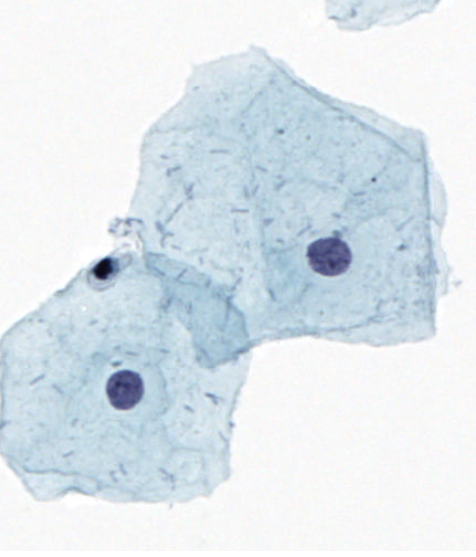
Papanicolaou-stained cervical cytology.
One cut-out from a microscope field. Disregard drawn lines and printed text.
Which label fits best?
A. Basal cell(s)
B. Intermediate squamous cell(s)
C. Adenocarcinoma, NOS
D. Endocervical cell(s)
B. Intermediate squamous cell(s)